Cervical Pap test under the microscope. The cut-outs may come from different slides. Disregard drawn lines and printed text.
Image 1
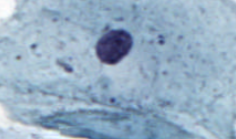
Finding: intermediate squamous cell(s)
Category: normal cellular component
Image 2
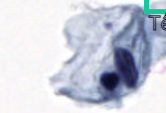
Finding: superficial squamous cell(s)
Category: normal cellular component
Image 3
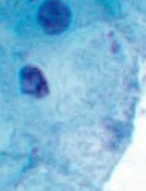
Finding: superficial squamous cell(s)
Category: normal cellular component